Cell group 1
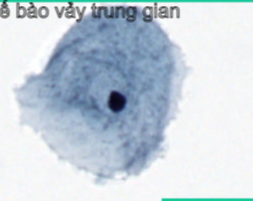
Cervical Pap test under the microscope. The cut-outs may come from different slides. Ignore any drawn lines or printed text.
This shows superficial squamous cell(s).
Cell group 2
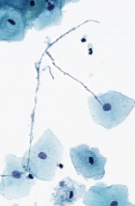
Read as fungal organisms morphologically consistent with Candida spp.
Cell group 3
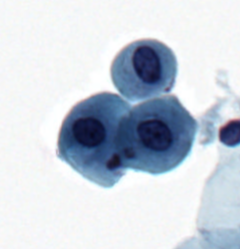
ASC-US.
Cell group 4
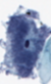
Seen here: Gardnerella vaginalis (shift in flora suggestive of bacterial vaginosis) (category: organism).
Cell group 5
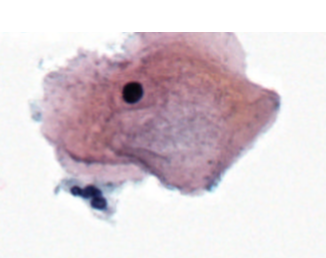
The finding here is superficial squamous cell(s).